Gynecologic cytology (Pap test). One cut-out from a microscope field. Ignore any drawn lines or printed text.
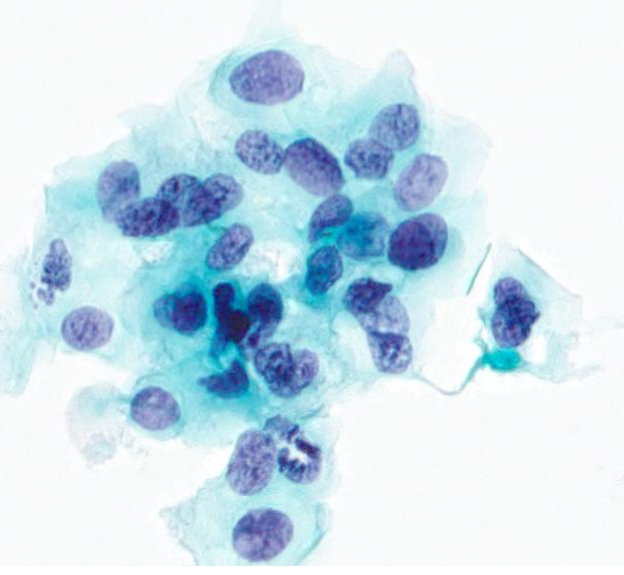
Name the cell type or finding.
Interpretation: ASC-H.